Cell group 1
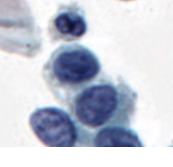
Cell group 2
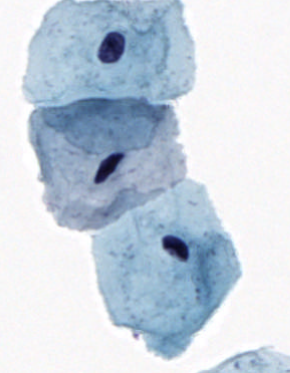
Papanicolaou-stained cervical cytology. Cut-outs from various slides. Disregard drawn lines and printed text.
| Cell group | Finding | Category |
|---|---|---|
| 1 | HSIL | epithelial cell abnormality, squamous |
| 2 | intermediate squamous cell(s) | normal cellular component |